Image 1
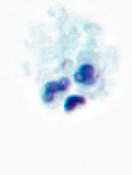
Pap test, light microscopy.
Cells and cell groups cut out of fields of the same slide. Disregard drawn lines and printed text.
Neutrophil(s).
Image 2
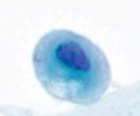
Seen here: squamous metaplasia (category: non-neoplastic finding).